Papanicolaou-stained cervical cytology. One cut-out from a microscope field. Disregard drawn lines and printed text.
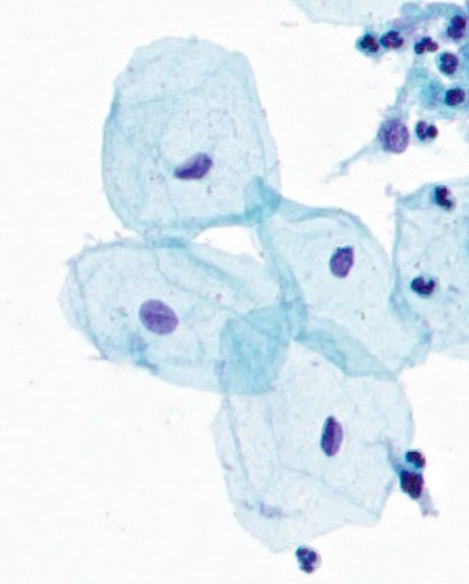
This shows intermediate squamous cell(s).